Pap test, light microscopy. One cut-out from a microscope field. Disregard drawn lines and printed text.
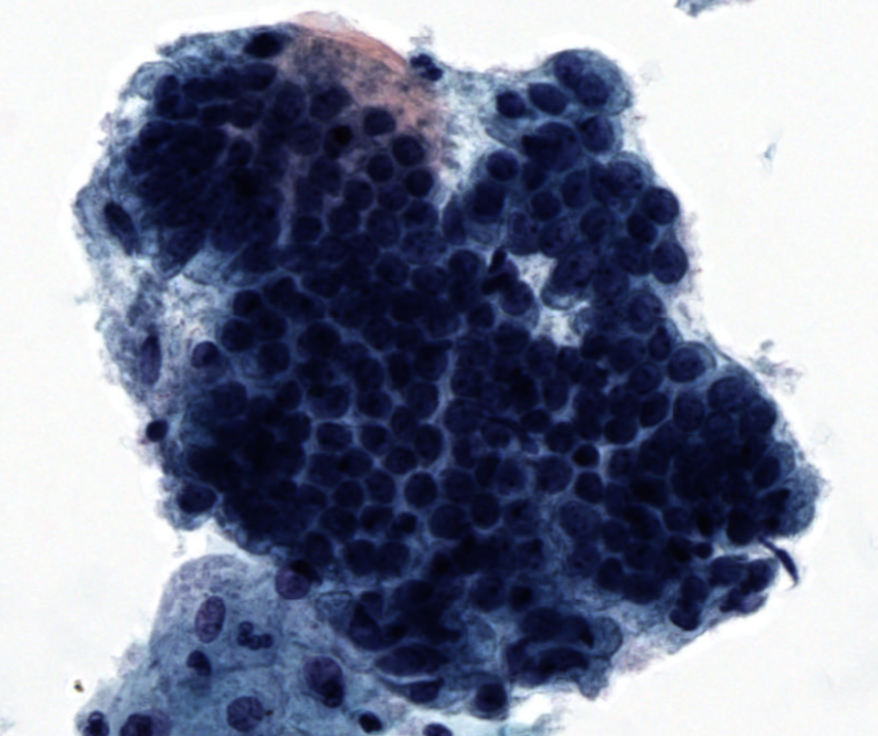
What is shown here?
The finding here is endocervical glandular cell(s).